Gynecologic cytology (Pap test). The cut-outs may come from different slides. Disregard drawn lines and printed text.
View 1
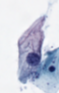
ASC-US.
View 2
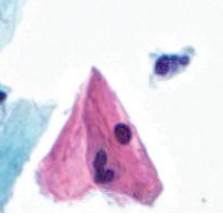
Read as superficial squamous cell(s).
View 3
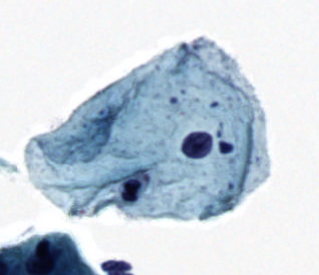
Intermediate squamous cell(s).
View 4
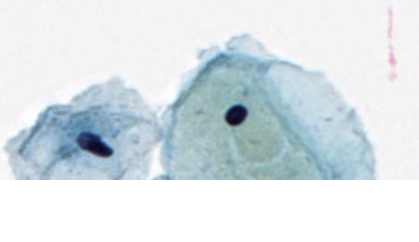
Superficial squamous cell(s).